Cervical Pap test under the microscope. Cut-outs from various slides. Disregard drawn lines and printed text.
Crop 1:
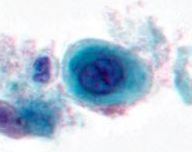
{"finding": "HSIL", "category": "epithelial cell abnormality, squamous"}
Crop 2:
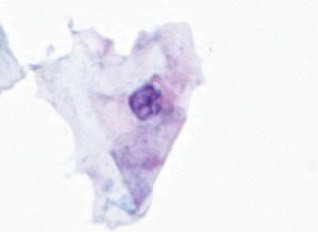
{"finding": "intermediate squamous cell(s)", "category": "normal cellular component"}
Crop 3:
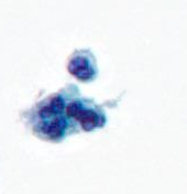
{"finding": "neutrophil(s)"}
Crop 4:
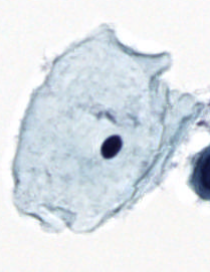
{"finding": "superficial squamous cell(s)", "category": "normal cellular component"}